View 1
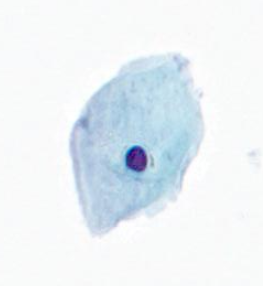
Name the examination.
Cervical Pap test under the microscope.
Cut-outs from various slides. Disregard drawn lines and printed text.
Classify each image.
Superficial squamous cell(s).
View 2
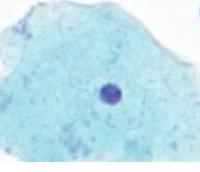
Seen here: superficial squamous cell(s) (category: normal cellular component).
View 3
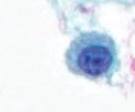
Seen here: squamous metaplasia (category: non-neoplastic finding).
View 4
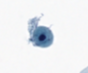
Seen here: squamous metaplasia (category: non-neoplastic finding).
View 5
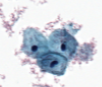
Seen here: squamous metaplasia (category: non-neoplastic finding).